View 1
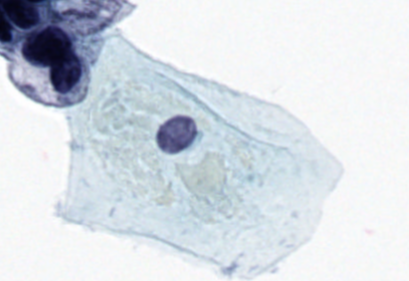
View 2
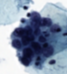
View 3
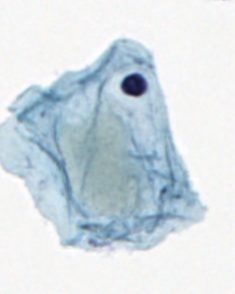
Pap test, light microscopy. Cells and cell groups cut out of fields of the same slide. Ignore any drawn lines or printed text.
View 1: intermediate squamous cell(s)
View 2: ASC-H
View 3: superficial squamous cell(s)